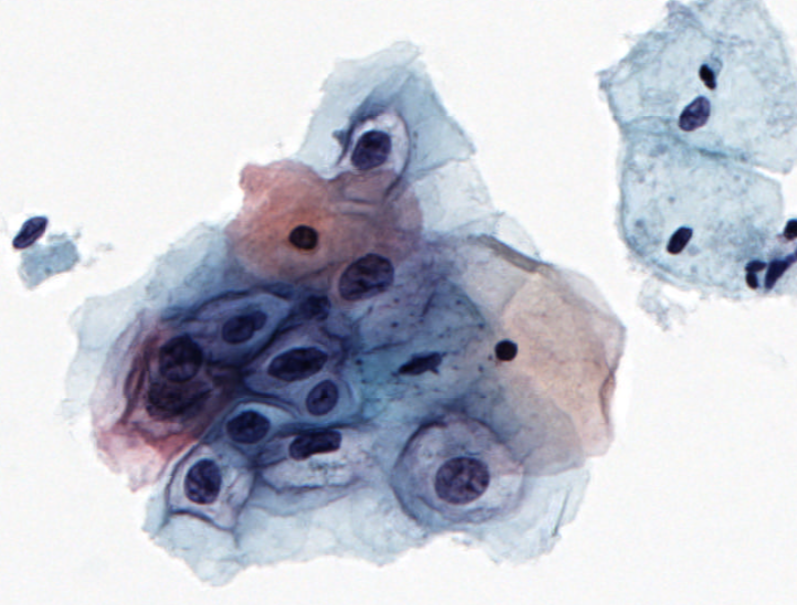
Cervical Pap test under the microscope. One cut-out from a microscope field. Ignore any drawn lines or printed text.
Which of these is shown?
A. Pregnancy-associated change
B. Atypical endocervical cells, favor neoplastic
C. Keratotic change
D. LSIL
D. LSIL